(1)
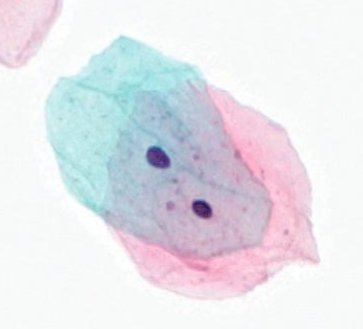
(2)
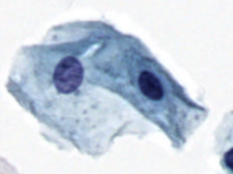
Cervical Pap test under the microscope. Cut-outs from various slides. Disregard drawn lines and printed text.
Image 1: superficial squamous cell(s)
Image 2: intermediate squamous cell(s)